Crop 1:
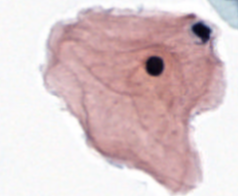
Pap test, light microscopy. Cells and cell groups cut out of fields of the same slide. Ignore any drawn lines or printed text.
{"finding": "superficial squamous cell(s)", "category": "normal cellular component"}
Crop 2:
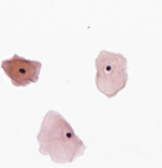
{"finding": "superficial squamous cell(s)", "category": "normal cellular component"}
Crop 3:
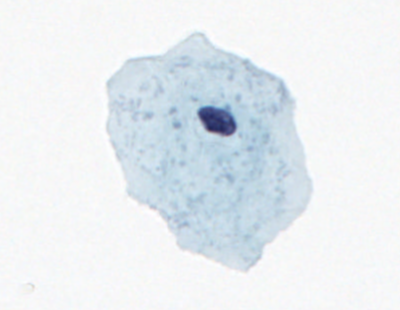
{"finding": "intermediate squamous cell(s)", "category": "normal cellular component"}
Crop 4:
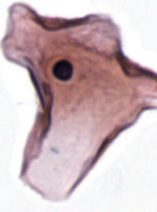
{"finding": "superficial squamous cell(s)", "category": "normal cellular component"}
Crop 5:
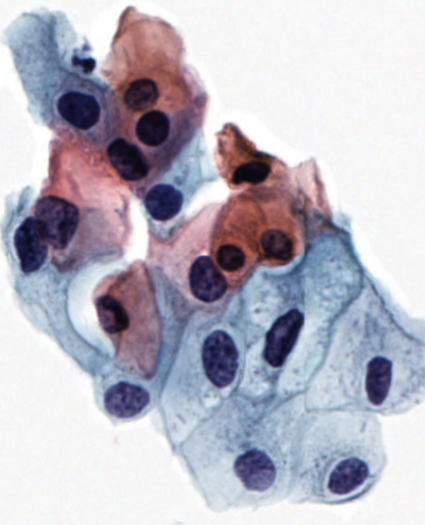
{"finding": "LSIL", "category": "epithelial cell abnormality, squamous"}
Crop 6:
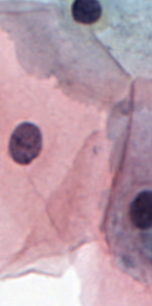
{"finding": "intermediate squamous cell(s)", "category": "normal cellular component"}
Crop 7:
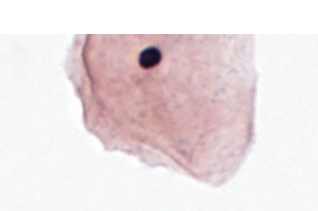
{"finding": "superficial squamous cell(s)", "category": "normal cellular component"}
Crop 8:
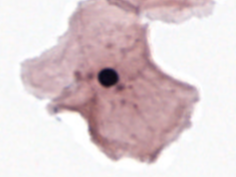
{"finding": "superficial squamous cell(s)", "category": "normal cellular component"}